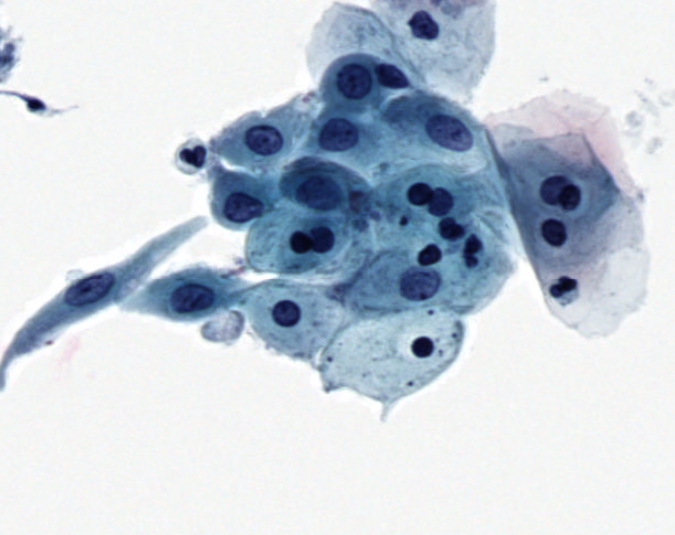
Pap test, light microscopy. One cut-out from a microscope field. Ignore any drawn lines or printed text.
{"finding": "squamous metaplasia", "category": "non-neoplastic finding"}